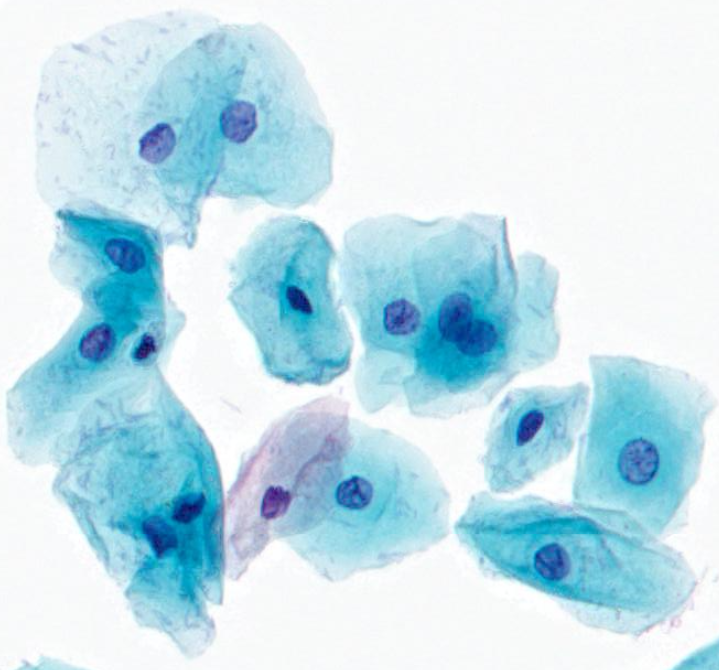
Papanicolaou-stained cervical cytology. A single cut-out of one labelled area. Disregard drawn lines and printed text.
Intermediate squamous cell(s).